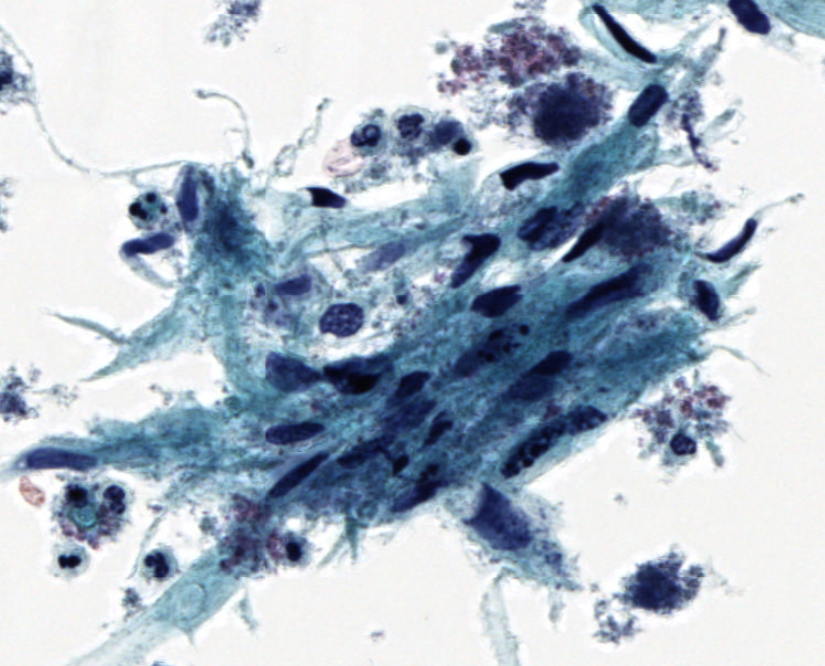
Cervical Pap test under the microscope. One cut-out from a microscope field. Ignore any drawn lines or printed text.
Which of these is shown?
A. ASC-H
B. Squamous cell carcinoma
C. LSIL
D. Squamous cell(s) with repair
B. Squamous cell carcinoma